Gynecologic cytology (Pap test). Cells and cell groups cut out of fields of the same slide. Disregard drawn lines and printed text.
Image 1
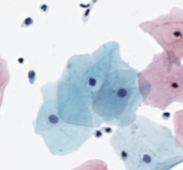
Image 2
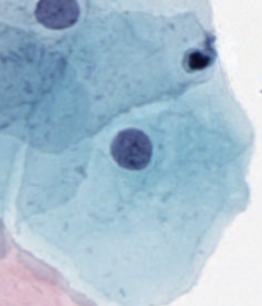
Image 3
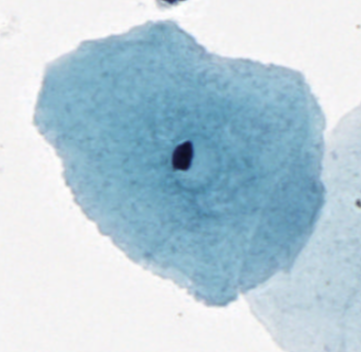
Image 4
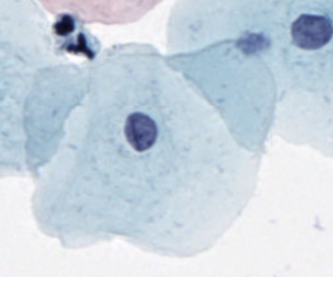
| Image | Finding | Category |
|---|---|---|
| 1 | intermediate squamous cell(s) | normal cellular component |
| 2 | intermediate squamous cell(s) | normal cellular component |
| 3 | superficial squamous cell(s) | normal cellular component |
| 4 | intermediate squamous cell(s) | normal cellular component |